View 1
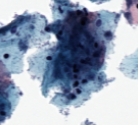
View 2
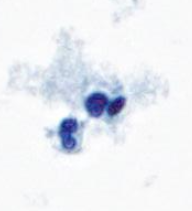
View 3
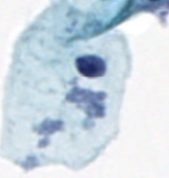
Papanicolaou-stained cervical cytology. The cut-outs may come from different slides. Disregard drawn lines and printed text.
View 1: shift in flora suggestive of bacterial vaginosis
View 2: polymorphonuclear neutrophil(s)
View 3: superficial squamous cell(s)